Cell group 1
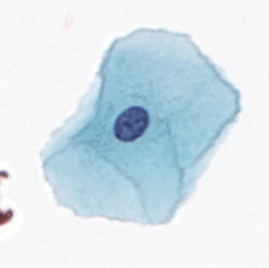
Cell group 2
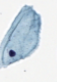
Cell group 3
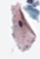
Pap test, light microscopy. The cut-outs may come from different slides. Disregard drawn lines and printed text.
Cell group 1: intermediate squamous cell(s)
Cell group 2: superficial squamous cell(s)
Cell group 3: superficial squamous cell(s)